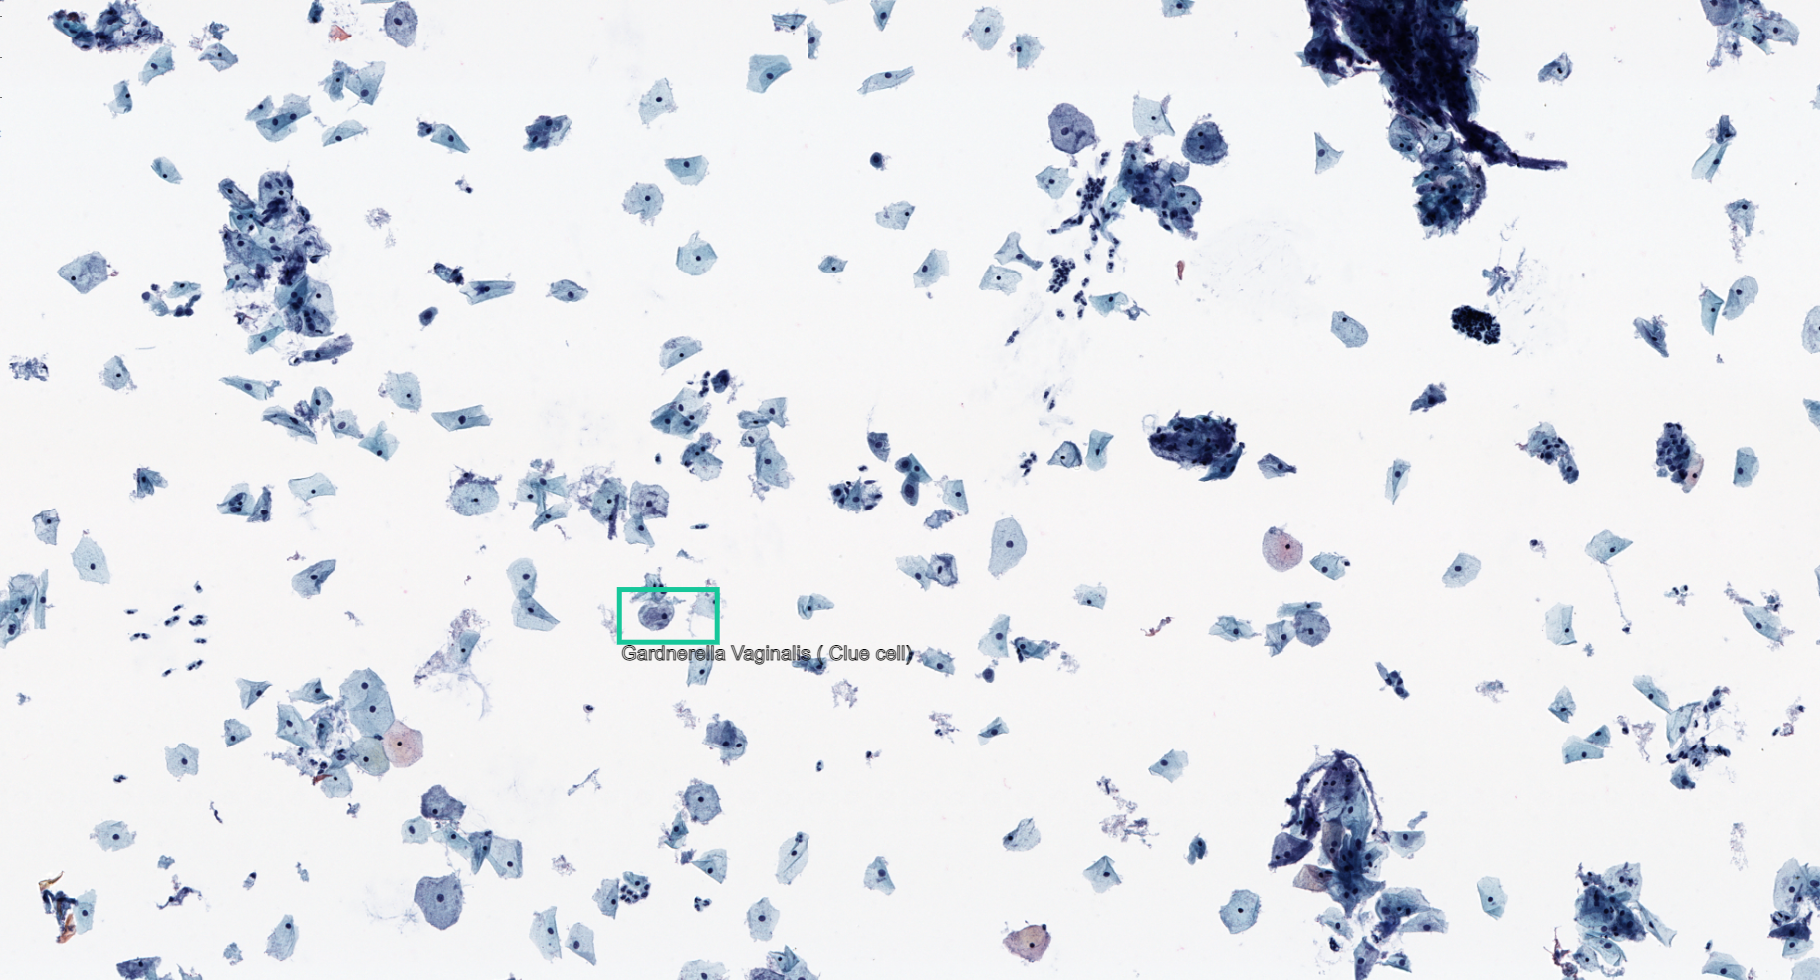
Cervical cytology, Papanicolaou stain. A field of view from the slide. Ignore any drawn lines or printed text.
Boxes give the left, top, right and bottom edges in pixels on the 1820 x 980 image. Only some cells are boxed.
1. Shift in flora suggestive of bacterial vaginosis: left=349, top=0, right=435, bottom=52
2. Shift in flora suggestive of bacterial vaginosis: left=393, top=867, right=491, bottom=942
3. Shift in flora suggestive of bacterial vaginosis: left=405, top=768, right=485, bottom=825
4. Shift in flora suggestive of bacterial vaginosis: left=408, top=771, right=475, bottom=838
5. Shift in flora suggestive of bacterial vaginosis: left=617, top=580, right=710, bottom=652
6. Shift in flora suggestive of bacterial vaginosis: left=619, top=590, right=717, bottom=642
7. Shift in flora suggestive of bacterial vaginosis: left=643, top=762, right=786, bottom=857
8. Squamous metaplasia: left=859, top=409, right=977, bottom=528
9. Shift in flora suggestive of bacterial vaginosis: left=1029, top=84, right=1129, bottom=190
10. Shift in flora suggestive of bacterial vaginosis: left=1266, top=589, right=1364, bottom=659